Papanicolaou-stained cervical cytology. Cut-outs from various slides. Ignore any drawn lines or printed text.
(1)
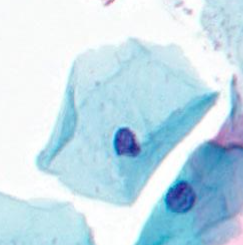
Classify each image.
Seen here: intermediate squamous cell(s) (category: normal cellular component).
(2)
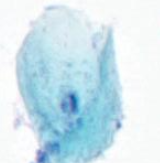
This shows superficial squamous cell(s).
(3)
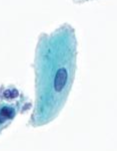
Read as squamous metaplasia.